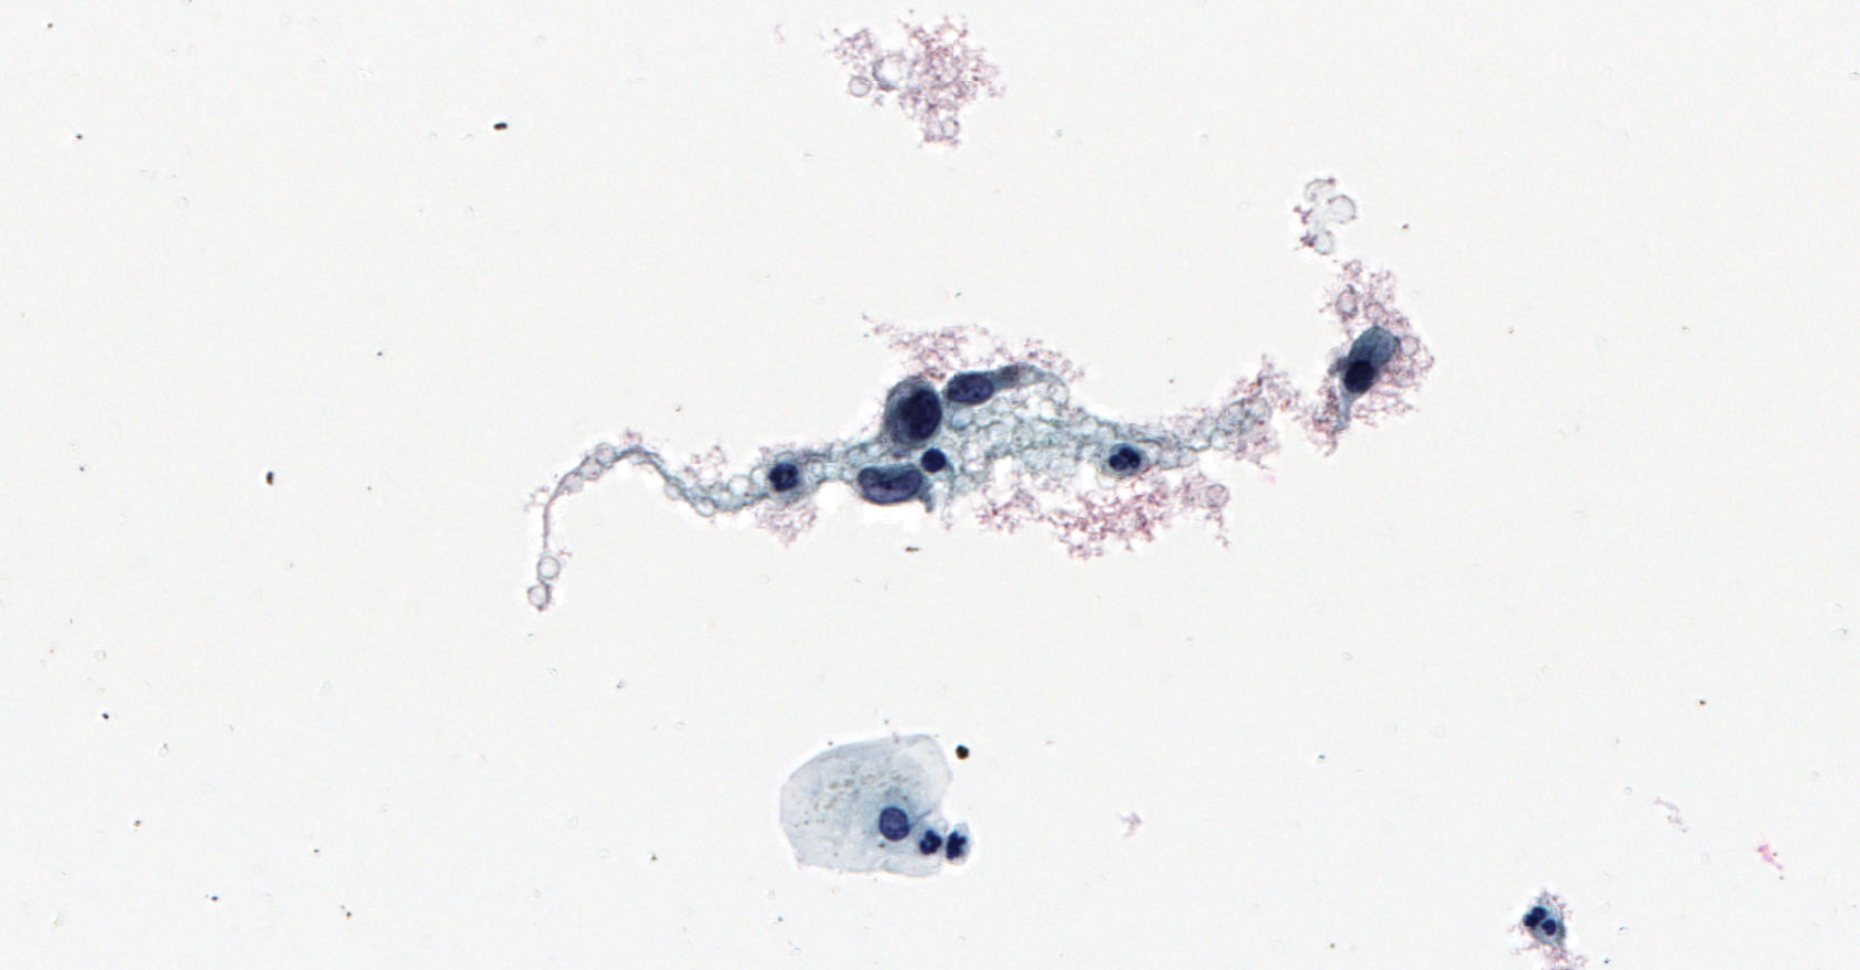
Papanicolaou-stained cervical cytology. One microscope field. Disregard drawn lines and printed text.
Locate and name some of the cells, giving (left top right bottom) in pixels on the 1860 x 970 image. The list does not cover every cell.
1. High-grade squamous intraepithelial lesion (HSIL): (663 278 1179 640)
2. Intermediate squamous cell(s): (724 694 1032 918)